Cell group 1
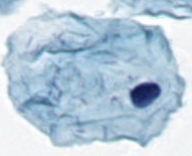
Pap test, light microscopy.
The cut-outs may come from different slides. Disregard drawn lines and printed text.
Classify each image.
Seen here: intermediate squamous cell(s) (category: normal cellular component).
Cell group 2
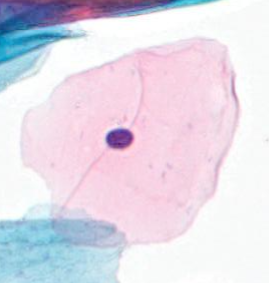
This shows superficial squamous cell(s).
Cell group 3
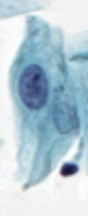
Interpretation: intermediate squamous cell(s).
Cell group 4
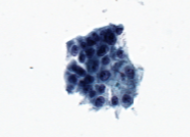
Atypical glandular cells, favor neoplastic (AGC-FN). Category: epithelial cell abnormality, glandular.
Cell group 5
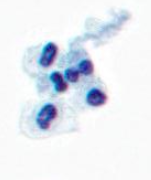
Interpretation: polymorphonuclear neutrophil(s).
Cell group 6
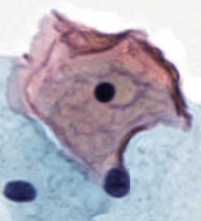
This shows superficial squamous cell(s).
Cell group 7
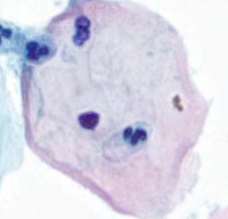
This shows superficial squamous cell(s).
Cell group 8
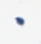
Interpretation: Trichomonas vaginalis.